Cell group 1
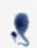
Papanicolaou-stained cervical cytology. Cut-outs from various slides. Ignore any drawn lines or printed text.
Read as squamous metaplasia.
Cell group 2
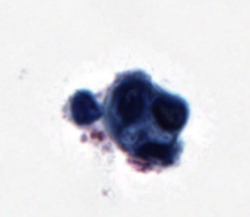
Seen here: atypical squamous cells, cannot exclude HSIL (ASC-H) (category: epithelial cell abnormality, squamous).